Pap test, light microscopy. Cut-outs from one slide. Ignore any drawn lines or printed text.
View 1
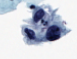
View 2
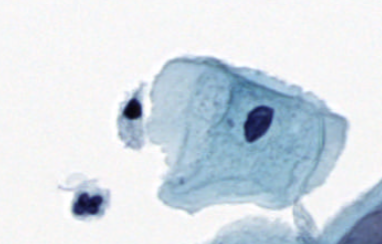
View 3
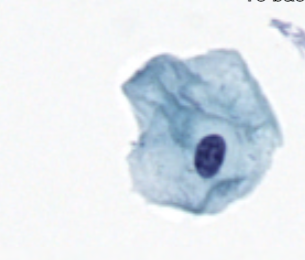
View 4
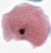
View 1: ASC-H
View 2: intermediate squamous cell(s)
View 3: intermediate squamous cell(s)
View 4: superficial squamous cell(s)